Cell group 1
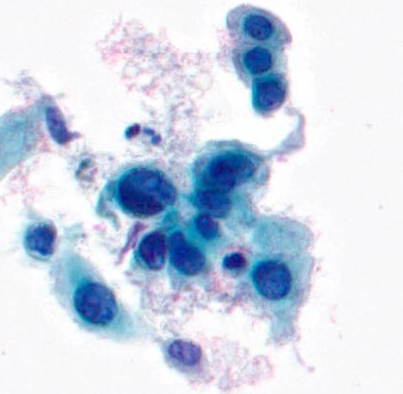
Papanicolaou-stained cervical cytology.
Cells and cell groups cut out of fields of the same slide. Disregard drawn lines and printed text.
Finding: HSIL
Category: epithelial cell abnormality, squamous
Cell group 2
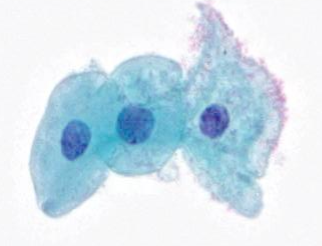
Finding: squamous metaplasia
Category: non-neoplastic finding
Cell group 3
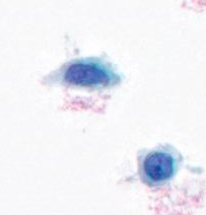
Finding: HSIL
Category: epithelial cell abnormality, squamous